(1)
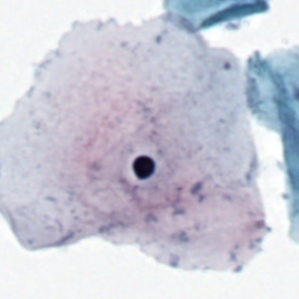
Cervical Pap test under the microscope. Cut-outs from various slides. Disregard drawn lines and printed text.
Seen here: superficial squamous cell(s) (category: normal cellular component).
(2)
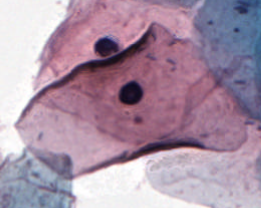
Seen here: superficial squamous cell(s) (category: normal cellular component).
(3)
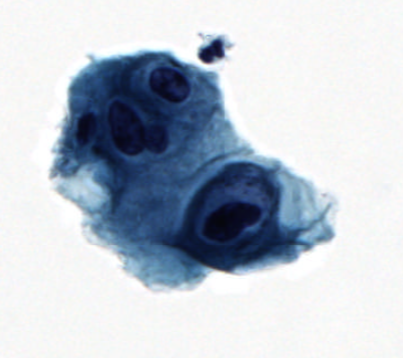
Low-grade squamous intraepithelial lesion (LSIL). Category: epithelial cell abnormality, squamous.
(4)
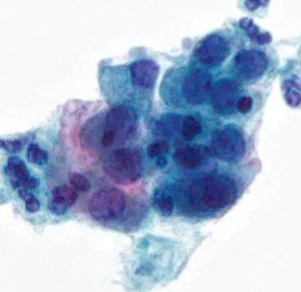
This shows endocervical cell(s).
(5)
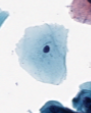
Intermediate squamous cell(s).
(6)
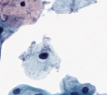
The finding here is intermediate squamous cell(s).